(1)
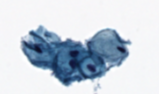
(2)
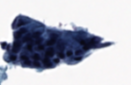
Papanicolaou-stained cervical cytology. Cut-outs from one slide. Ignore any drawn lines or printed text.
Image 1: intermediate squamous cell(s)
Image 2: endocervical cell(s)